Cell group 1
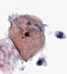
Papanicolaou-stained cervical cytology.
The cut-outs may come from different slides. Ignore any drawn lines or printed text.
Finding: superficial squamous cell(s)
Category: normal cellular component
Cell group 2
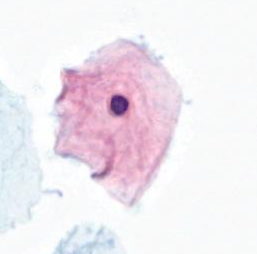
Finding: superficial squamous cell(s)
Category: normal cellular component
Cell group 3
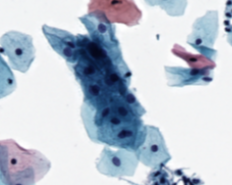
Finding: intermediate squamous cell(s)
Category: normal cellular component
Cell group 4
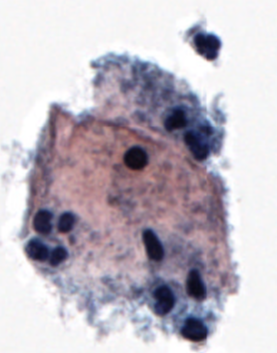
Finding: shift in flora suggestive of bacterial vaginosis
Category: organism
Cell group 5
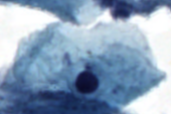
Finding: superficial squamous cell(s)
Category: normal cellular component